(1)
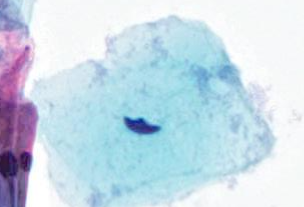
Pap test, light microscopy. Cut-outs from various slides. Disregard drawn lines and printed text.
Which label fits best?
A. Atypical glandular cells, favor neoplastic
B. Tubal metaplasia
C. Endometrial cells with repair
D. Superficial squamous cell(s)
D. Superficial squamous cell(s)
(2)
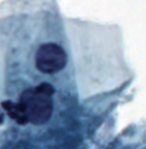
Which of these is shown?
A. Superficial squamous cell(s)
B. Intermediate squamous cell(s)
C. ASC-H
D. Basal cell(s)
B. Intermediate squamous cell(s)